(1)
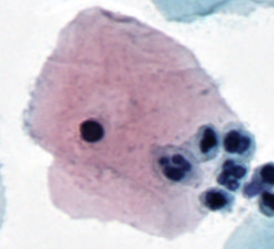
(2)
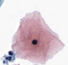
Pap test, light microscopy.
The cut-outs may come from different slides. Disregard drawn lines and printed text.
{"image_1": "superficial squamous cell(s)", "image_2": "superficial squamous cell(s)"}